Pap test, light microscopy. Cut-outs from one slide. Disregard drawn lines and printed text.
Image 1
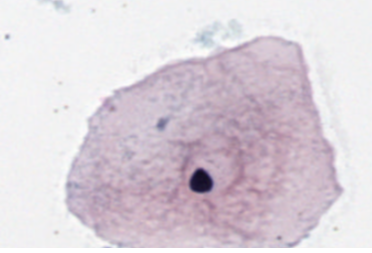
Finding: superficial squamous cell(s)
Category: normal cellular component
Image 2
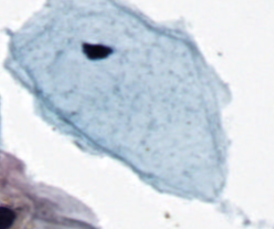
Finding: superficial squamous cell(s)
Category: normal cellular component
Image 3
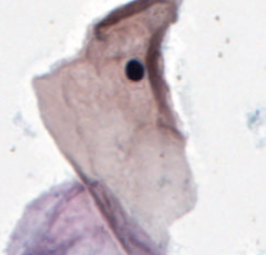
Finding: superficial squamous cell(s)
Category: normal cellular component